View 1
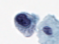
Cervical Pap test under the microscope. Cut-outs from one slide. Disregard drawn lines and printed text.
{"finding": "ASC-H", "category": "epithelial cell abnormality, squamous"}
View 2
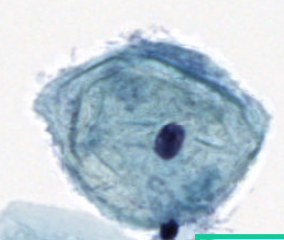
{"finding": "intermediate squamous cell(s)", "category": "normal cellular component"}
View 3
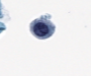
{"finding": "ASC-US", "category": "epithelial cell abnormality, squamous"}
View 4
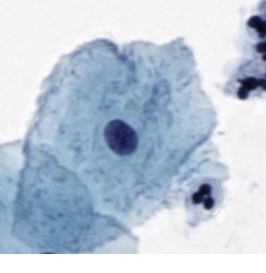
{"finding": "intermediate squamous cell(s)", "category": "normal cellular component"}
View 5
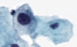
{"finding": "ASC-H", "category": "epithelial cell abnormality, squamous"}
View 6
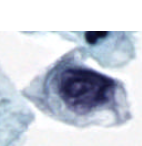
{"finding": "ASC-H", "category": "epithelial cell abnormality, squamous"}